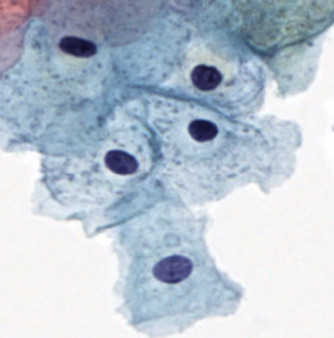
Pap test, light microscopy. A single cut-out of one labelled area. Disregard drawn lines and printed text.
Seen here: intermediate squamous cell(s) (category: normal cellular component).